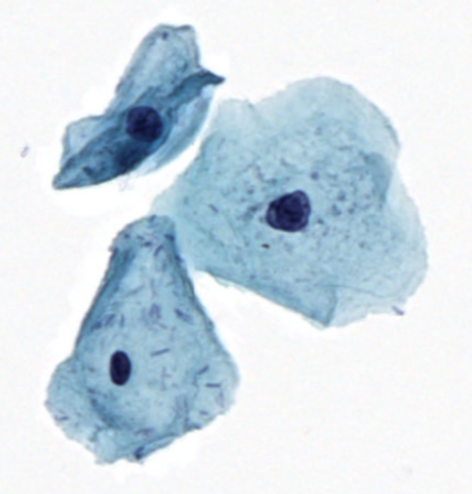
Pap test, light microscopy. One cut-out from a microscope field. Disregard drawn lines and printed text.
Finding: intermediate squamous cell(s)
Category: normal cellular component